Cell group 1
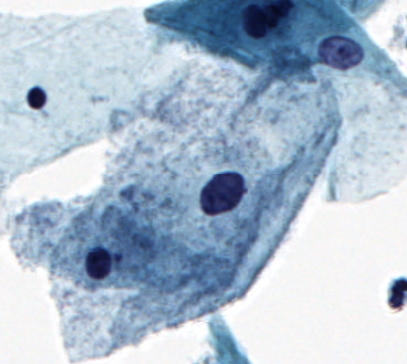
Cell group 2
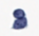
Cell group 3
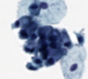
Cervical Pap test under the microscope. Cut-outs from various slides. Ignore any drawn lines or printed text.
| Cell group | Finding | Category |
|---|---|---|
| 1 | shift in flora suggestive of bacterial vaginosis | organism |
| 2 | endometrial cells | - |
| 3 | endocervical glandular cell(s) | normal cellular component |